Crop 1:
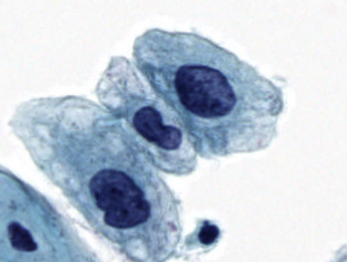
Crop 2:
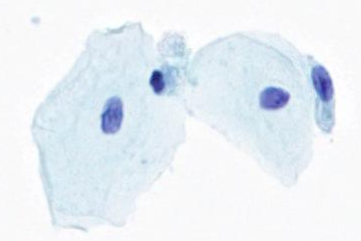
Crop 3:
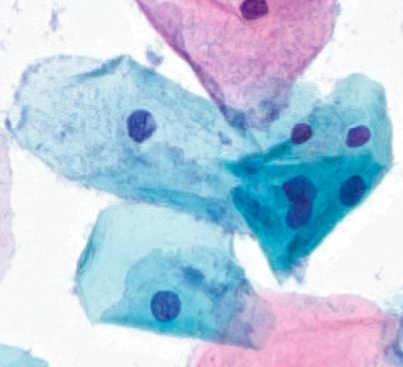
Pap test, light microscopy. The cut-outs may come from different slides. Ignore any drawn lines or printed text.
Crop 1: LSIL
Crop 2: intermediate squamous cell(s)
Crop 3: intermediate squamous cell(s)